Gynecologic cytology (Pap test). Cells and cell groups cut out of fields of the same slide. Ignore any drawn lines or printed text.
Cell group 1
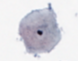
Superficial squamous cell(s). Category: normal cellular component.
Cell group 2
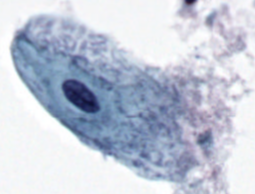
Interpretation: intermediate squamous cell(s).
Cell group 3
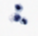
Interpretation: polymorphonuclear neutrophil(s).
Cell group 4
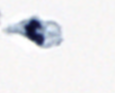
This shows polymorphonuclear neutrophil(s).
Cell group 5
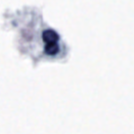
Polymorphonuclear neutrophil(s).